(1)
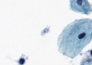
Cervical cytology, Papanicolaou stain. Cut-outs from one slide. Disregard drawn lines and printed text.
Trichomonas vaginalis. Category: organism.
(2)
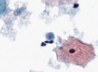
The finding here is Trichomonas vaginalis.
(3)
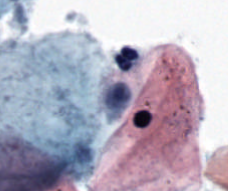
The finding here is Trichomonas vaginalis.
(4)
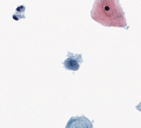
Seen here: Trichomonas vaginalis (category: organism).
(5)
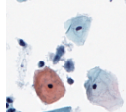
This shows Trichomonas vaginalis.
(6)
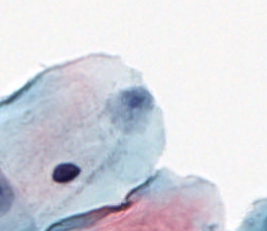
Seen here: Trichomonas vaginalis (category: organism).
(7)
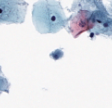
Read as Trichomonas vaginalis.
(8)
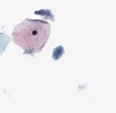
This shows Trichomonas vaginalis.